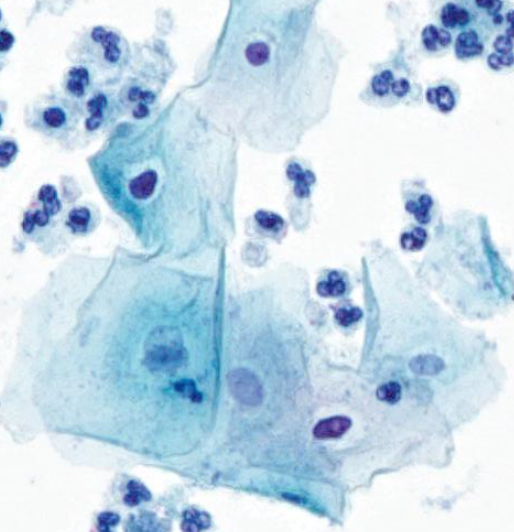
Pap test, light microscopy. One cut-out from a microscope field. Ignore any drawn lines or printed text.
Read as intermediate squamous cell(s).